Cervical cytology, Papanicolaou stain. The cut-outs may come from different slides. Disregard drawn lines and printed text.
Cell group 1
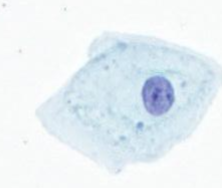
{"finding": "intermediate squamous cell(s)", "category": "normal cellular component"}
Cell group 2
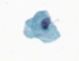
{"finding": "intermediate squamous cell(s)", "category": "normal cellular component"}
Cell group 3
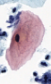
{"finding": "superficial squamous cell(s)", "category": "normal cellular component"}
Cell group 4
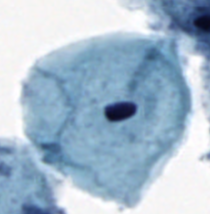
{"finding": "superficial squamous cell(s)", "category": "normal cellular component"}